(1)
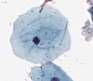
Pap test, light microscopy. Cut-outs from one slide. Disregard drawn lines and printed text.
Finding: intermediate squamous cell(s)
Category: normal cellular component
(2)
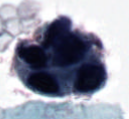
Finding: atypical glandular cells, NOS
Category: epithelial cell abnormality, glandular
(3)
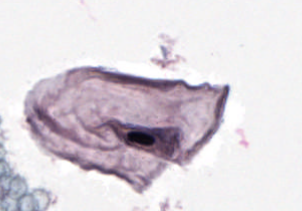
Finding: superficial squamous cell(s)
Category: normal cellular component
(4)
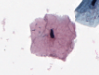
Finding: superficial squamous cell(s)
Category: normal cellular component
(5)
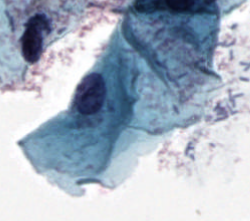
Finding: intermediate squamous cell(s)
Category: normal cellular component
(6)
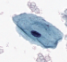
Finding: intermediate squamous cell(s)
Category: normal cellular component